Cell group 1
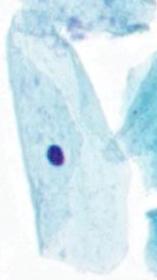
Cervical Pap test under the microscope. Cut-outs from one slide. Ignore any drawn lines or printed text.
Seen here: intermediate squamous cell(s) (category: normal cellular component).
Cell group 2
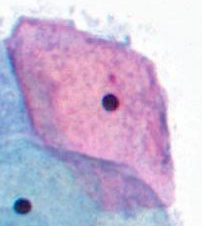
Seen here: superficial squamous cell(s) (category: normal cellular component).
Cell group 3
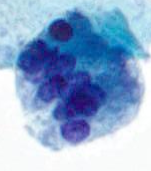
Endocervical cell(s). Category: normal cellular component.